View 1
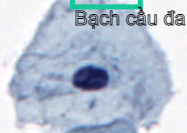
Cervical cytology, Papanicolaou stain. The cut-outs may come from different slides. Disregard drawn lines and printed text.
Intermediate squamous cell(s). Category: normal cellular component.
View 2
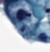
Read as LSIL.
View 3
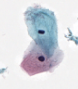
Seen here: superficial squamous cell(s) (category: normal cellular component).
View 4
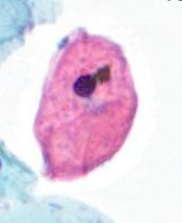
Read as superficial squamous cell(s).
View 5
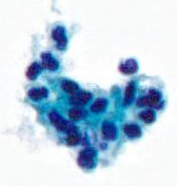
Read as polymorphonuclear neutrophil(s).
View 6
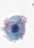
Squamous metaplasia. Category: non-neoplastic finding.